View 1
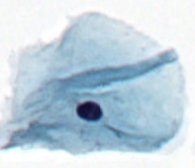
Pap test, light microscopy.
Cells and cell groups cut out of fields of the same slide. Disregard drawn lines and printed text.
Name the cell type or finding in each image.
Intermediate squamous cell(s). Category: normal cellular component.
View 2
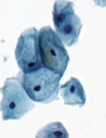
This shows superficial squamous cell(s).
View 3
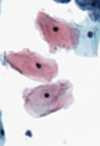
Superficial squamous cell(s). Category: normal cellular component.
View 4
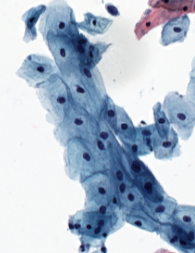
Intermediate squamous cell(s).